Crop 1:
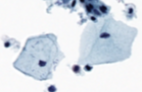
Cervical Pap test under the microscope.
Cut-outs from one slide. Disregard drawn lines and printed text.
{"finding": "superficial squamous cell(s)", "category": "normal cellular component"}
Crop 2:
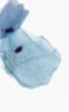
{"finding": "superficial squamous cell(s)", "category": "normal cellular component"}
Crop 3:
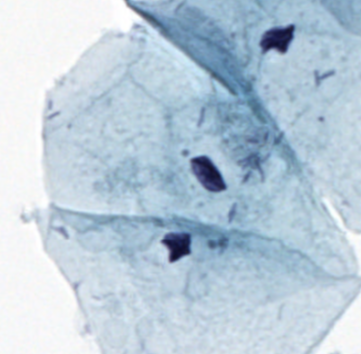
{"finding": "intermediate squamous cell(s)", "category": "normal cellular component"}